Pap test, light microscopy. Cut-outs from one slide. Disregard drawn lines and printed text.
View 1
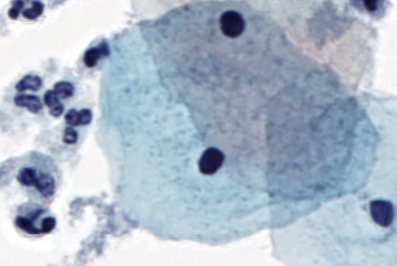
The finding here is shift in flora suggestive of bacterial vaginosis.
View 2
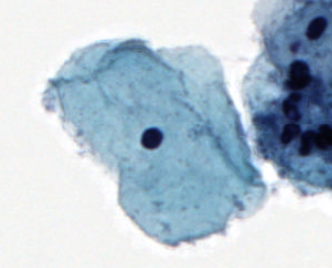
Read as superficial squamous cell(s).
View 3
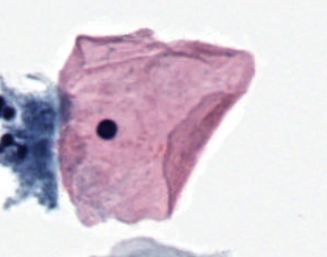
Seen here: superficial squamous cell(s) (category: normal cellular component).
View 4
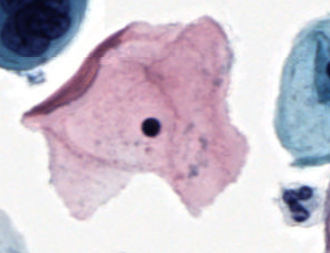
Seen here: superficial squamous cell(s) (category: normal cellular component).
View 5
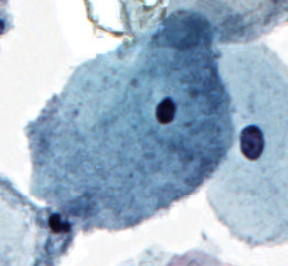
Seen here: intermediate squamous cell(s) (category: normal cellular component).